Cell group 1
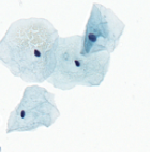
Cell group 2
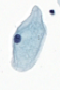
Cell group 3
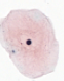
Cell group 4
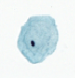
Pap test, light microscopy.
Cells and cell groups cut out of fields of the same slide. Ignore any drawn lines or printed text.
Cell group 1: superficial squamous cell(s)
Cell group 2: intermediate squamous cell(s)
Cell group 3: superficial squamous cell(s)
Cell group 4: superficial squamous cell(s)